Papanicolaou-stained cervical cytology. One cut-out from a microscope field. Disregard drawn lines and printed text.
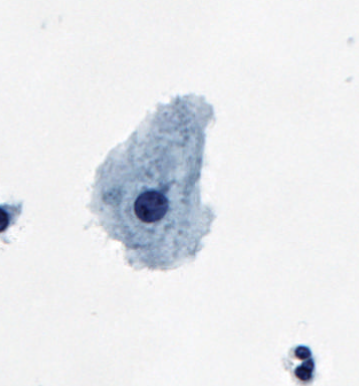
Finding: intermediate squamous cell(s)
Category: normal cellular component